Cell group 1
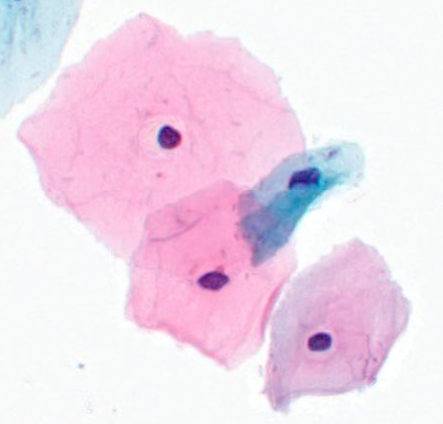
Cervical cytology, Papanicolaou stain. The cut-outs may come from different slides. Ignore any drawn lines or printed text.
{"finding": "superficial squamous cell(s)", "category": "normal cellular component"}
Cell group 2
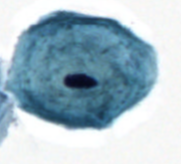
{"finding": "squamous metaplasia", "category": "non-neoplastic finding"}
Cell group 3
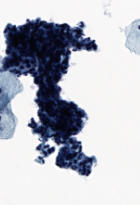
{"finding": "ASC-H", "category": "epithelial cell abnormality, squamous"}
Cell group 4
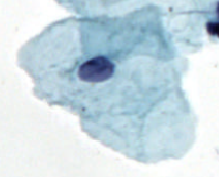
{"finding": "intermediate squamous cell(s)", "category": "normal cellular component"}
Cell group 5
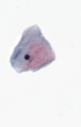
{"finding": "superficial squamous cell(s)", "category": "normal cellular component"}